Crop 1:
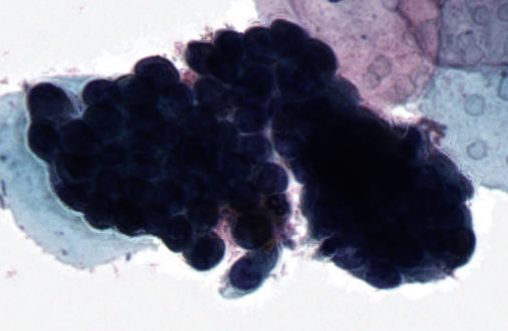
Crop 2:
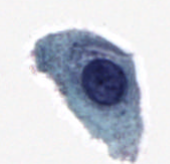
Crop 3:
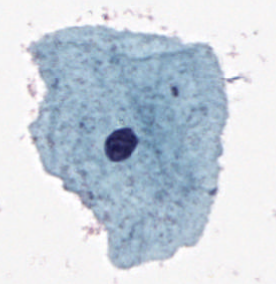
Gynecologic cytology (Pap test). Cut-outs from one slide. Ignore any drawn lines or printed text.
Crop 1: endocervical glandular cell(s)
Crop 2: parabasal cell(s)
Crop 3: intermediate squamous cell(s)